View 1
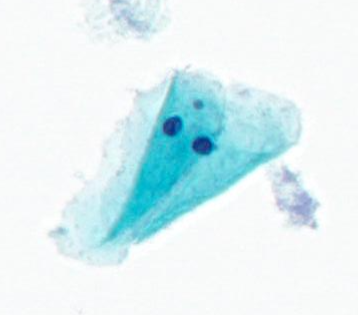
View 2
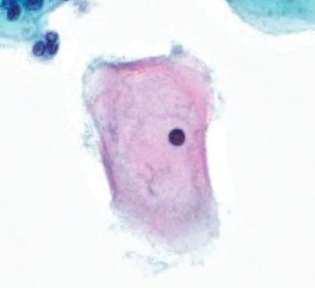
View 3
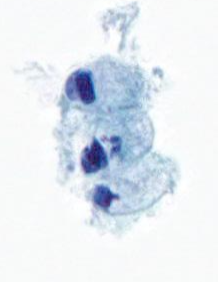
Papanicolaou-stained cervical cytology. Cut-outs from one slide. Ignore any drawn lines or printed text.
View 1: superficial squamous cell(s)
View 2: superficial squamous cell(s)
View 3: endocervical cell(s)